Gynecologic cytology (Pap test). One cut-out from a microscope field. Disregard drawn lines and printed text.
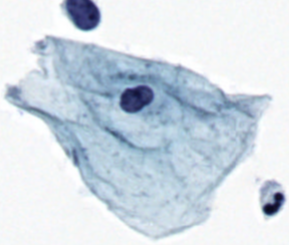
Interpretation: intermediate squamous cell(s).